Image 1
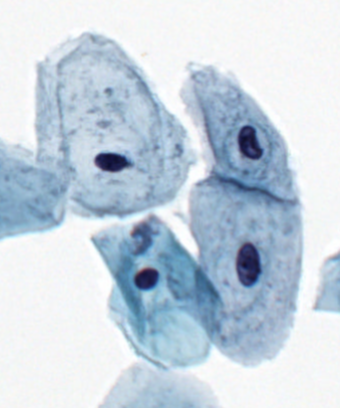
Pap test, light microscopy.
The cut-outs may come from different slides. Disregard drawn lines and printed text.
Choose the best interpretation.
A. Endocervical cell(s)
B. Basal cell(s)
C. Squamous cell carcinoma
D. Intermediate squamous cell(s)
D. Intermediate squamous cell(s)
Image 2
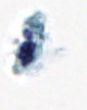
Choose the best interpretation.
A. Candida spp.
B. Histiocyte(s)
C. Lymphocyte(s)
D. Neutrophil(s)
D. Neutrophil(s)
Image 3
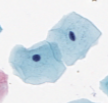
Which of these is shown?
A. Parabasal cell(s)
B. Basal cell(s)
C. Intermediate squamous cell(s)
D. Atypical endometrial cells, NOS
C. Intermediate squamous cell(s)